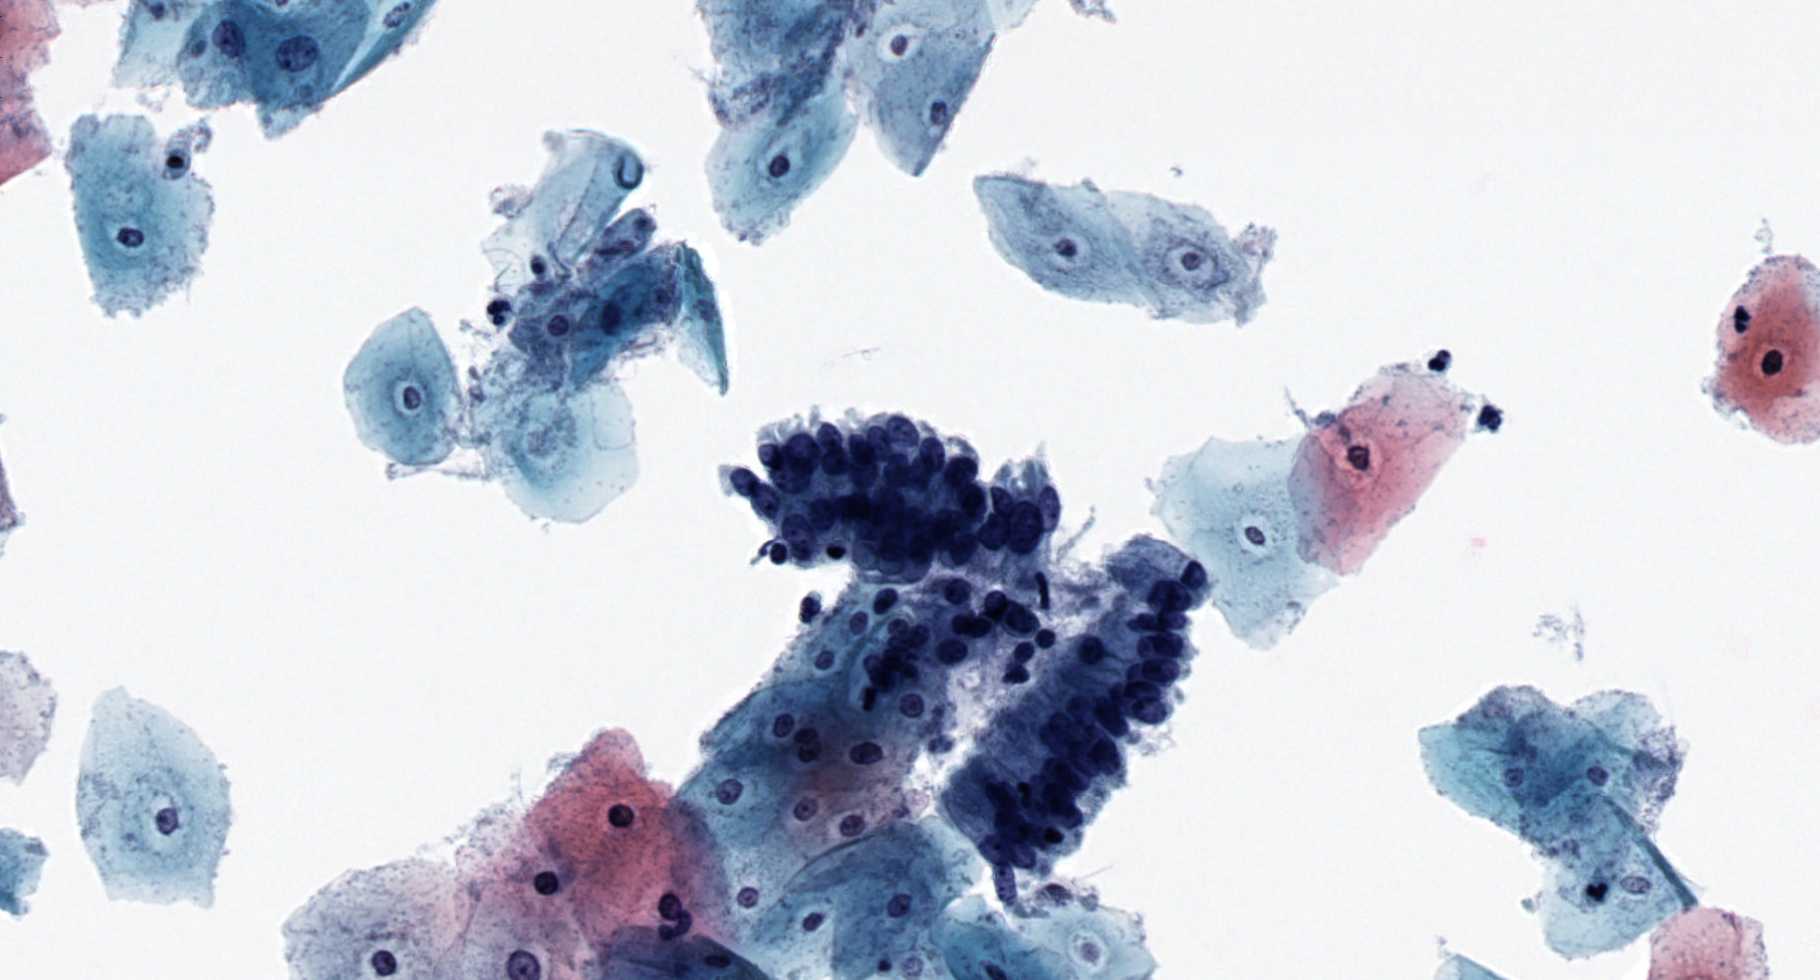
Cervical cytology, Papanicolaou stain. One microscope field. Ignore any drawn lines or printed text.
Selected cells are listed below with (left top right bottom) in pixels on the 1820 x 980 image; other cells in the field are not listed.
Squamous cell(s) with a perinuclear halo at (256 257 557 535)
Endocervical glandular cell(s) at (856 497 1353 908)
Squamous cell(s) with a perinuclear halo at (928 93 1313 416)